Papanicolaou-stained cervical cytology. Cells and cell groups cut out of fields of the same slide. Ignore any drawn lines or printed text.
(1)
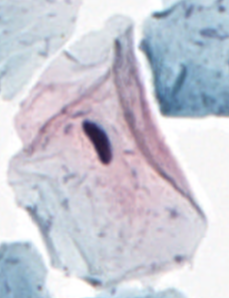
Read as superficial squamous cell(s).
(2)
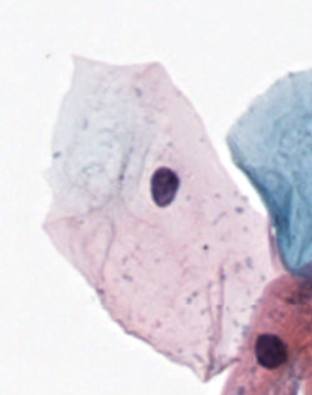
Read as superficial squamous cell(s).
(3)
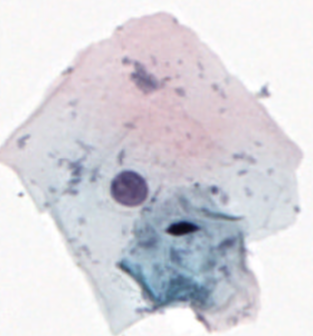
This shows intermediate squamous cell(s).
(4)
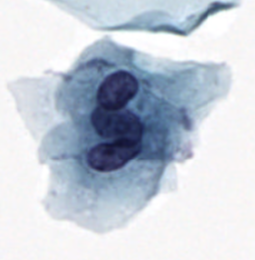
This shows atypical squamous cells of undetermined significance (ASC-US).
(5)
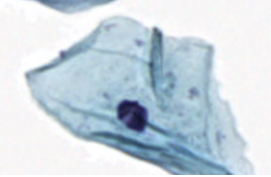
Read as superficial squamous cell(s).